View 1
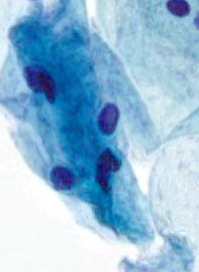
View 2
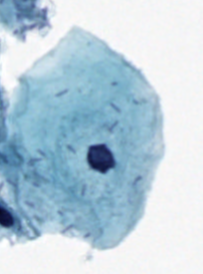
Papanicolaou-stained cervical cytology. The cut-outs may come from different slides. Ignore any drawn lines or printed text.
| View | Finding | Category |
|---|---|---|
| 1 | LSIL | epithelial cell abnormality, squamous |
| 2 | intermediate squamous cell(s) | normal cellular component |